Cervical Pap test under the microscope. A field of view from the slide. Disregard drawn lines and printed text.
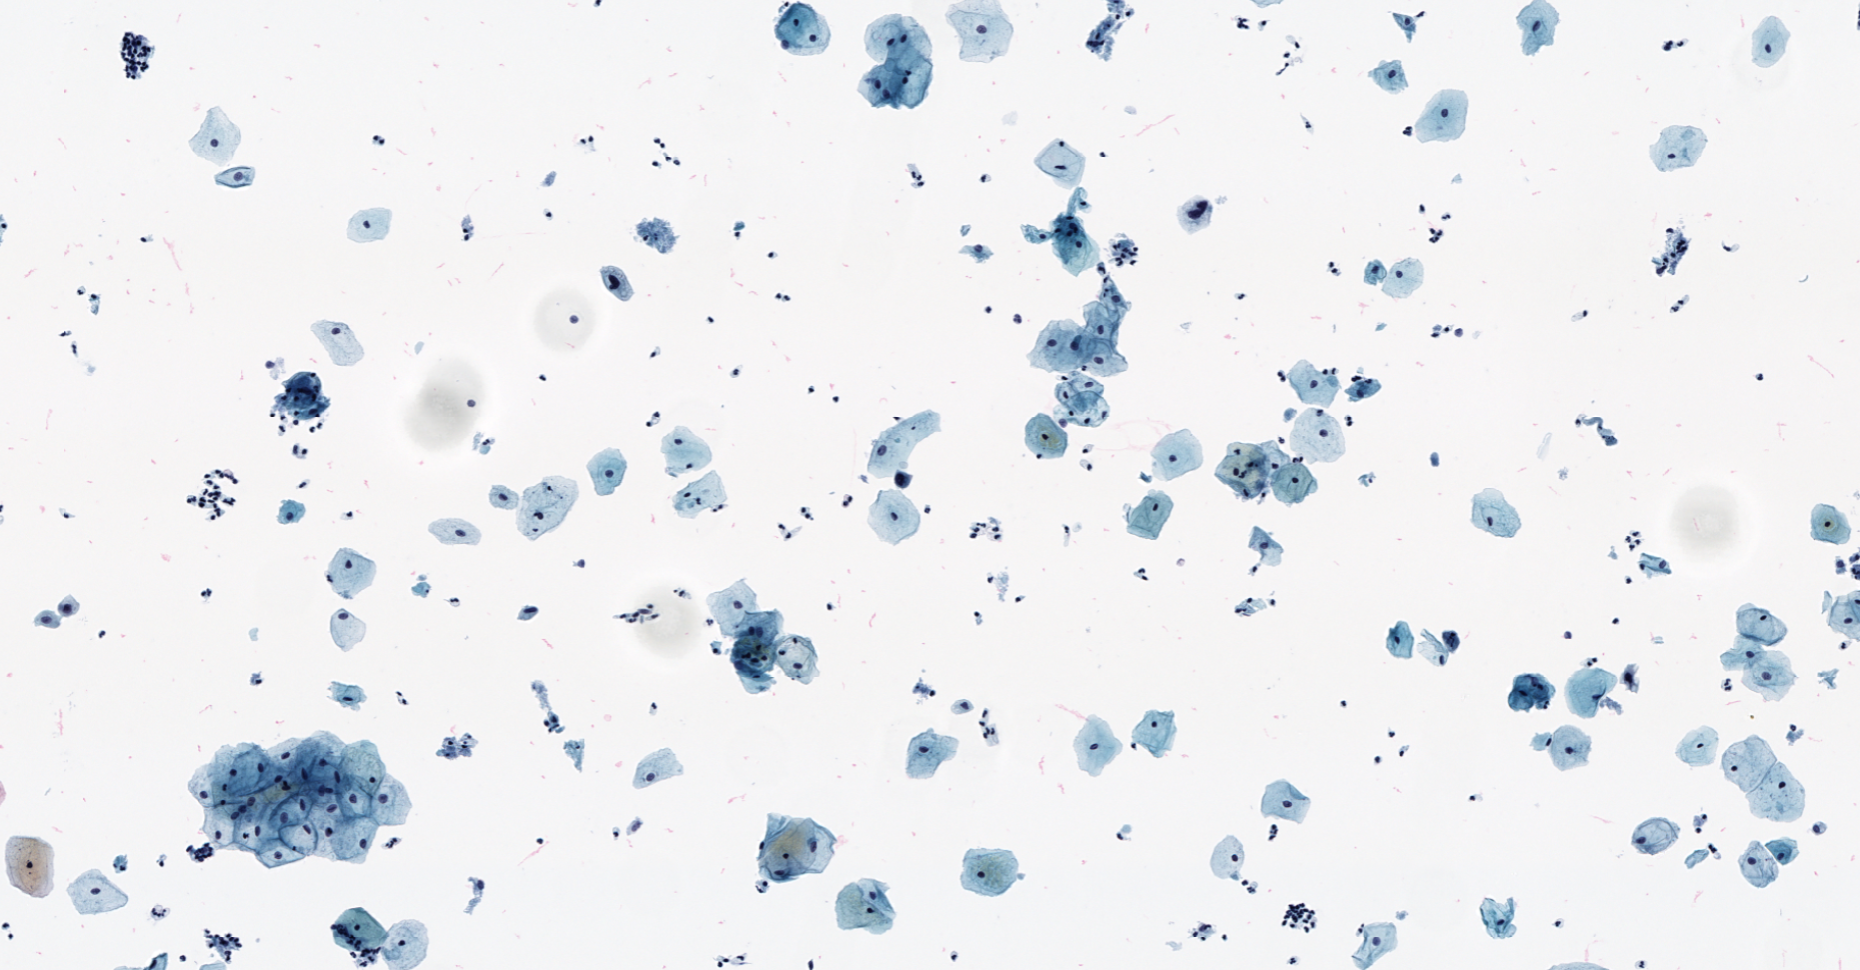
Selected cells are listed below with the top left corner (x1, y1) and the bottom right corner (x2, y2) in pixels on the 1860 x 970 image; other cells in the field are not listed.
Parabasal cell(s) at x1=255, y1=477, x2=321, y2=546
ASC-H at x1=877, y1=450, x2=927, y2=508
ASC-H at x1=1152, y1=169, x2=1247, y2=257